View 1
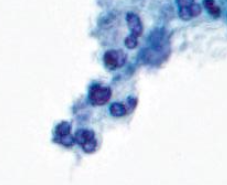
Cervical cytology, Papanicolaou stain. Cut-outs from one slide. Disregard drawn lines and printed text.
{"finding": "neutrophil(s)"}
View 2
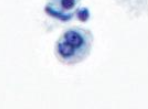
{"finding": "neutrophil(s)"}